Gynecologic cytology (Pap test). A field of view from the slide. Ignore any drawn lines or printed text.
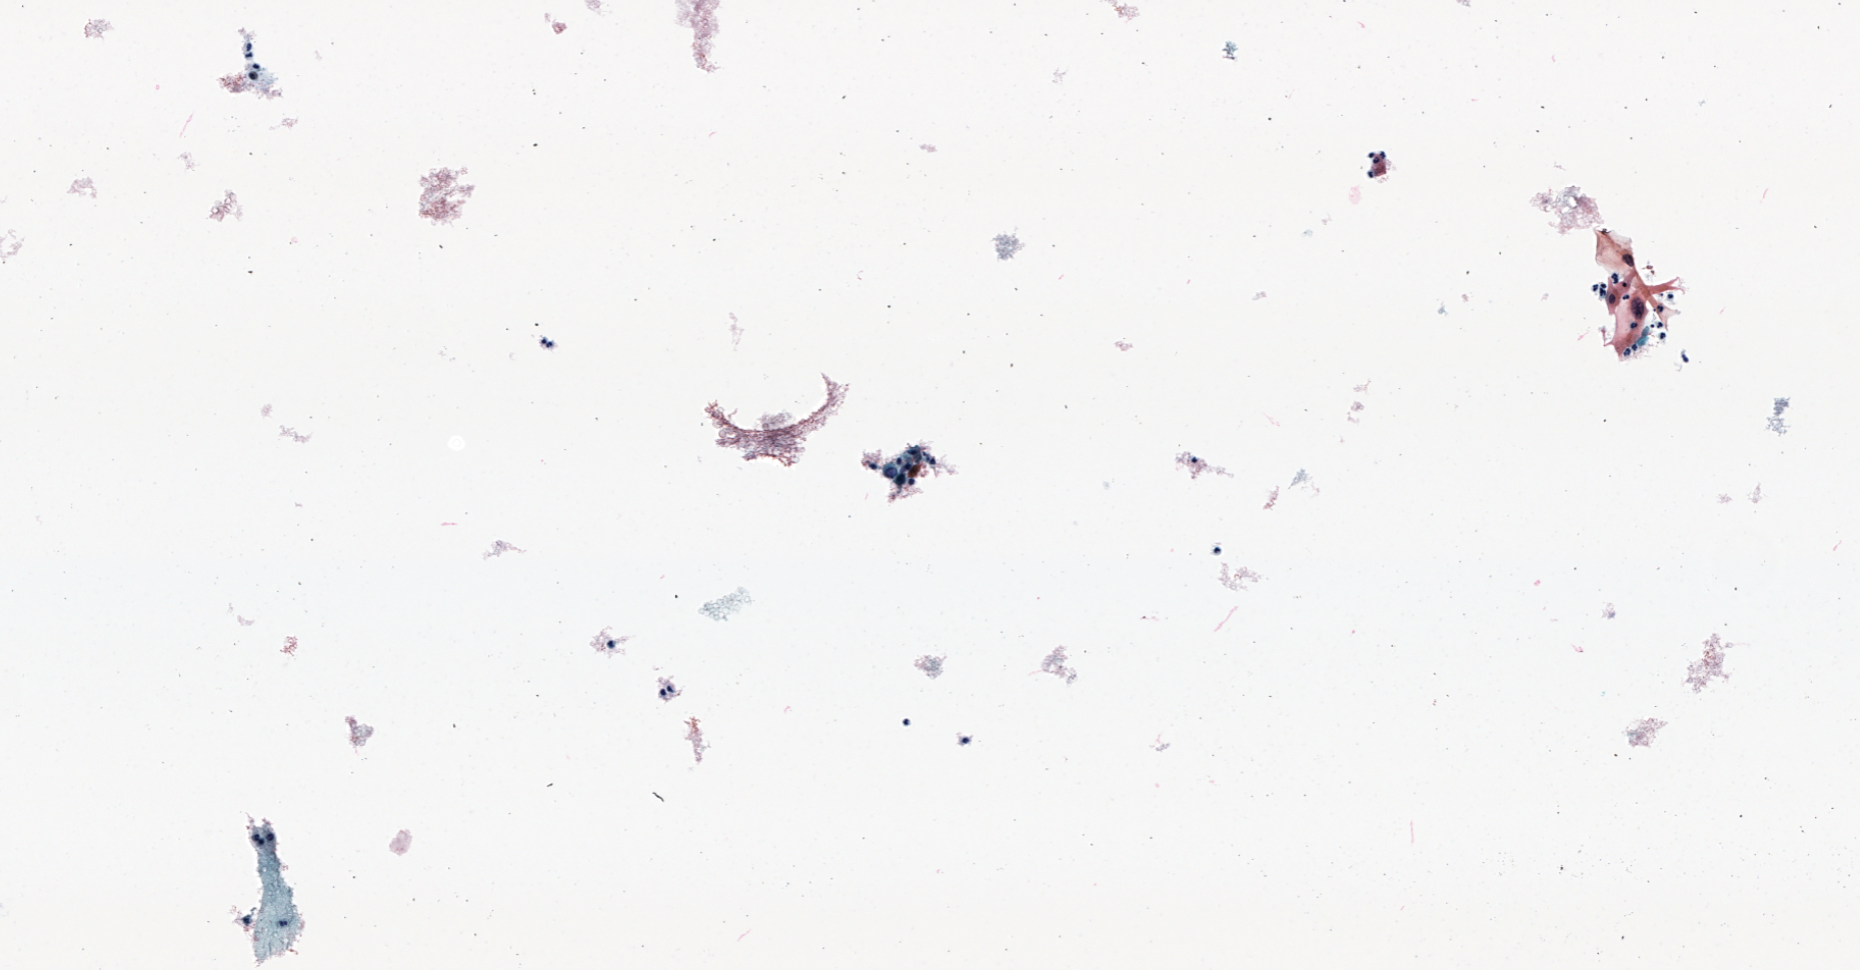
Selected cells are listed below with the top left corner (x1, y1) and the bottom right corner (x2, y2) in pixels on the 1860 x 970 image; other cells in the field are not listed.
Lymphocyte(s) at x1=941, y1=718, x2=998, y2=770
ASC-H at x1=1616, y1=274, x2=1683, y2=328